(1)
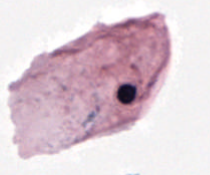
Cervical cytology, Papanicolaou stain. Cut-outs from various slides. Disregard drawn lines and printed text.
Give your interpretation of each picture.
The finding here is superficial squamous cell(s).
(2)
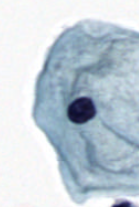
The finding here is superficial squamous cell(s).
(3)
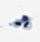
Read as neutrophil(s).
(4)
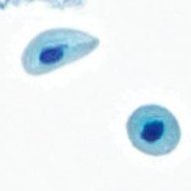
Parabasal cell(s).
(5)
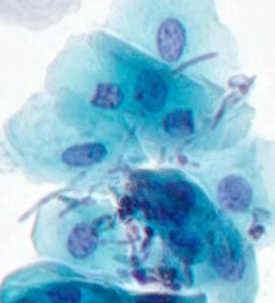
This shows Candida spp.